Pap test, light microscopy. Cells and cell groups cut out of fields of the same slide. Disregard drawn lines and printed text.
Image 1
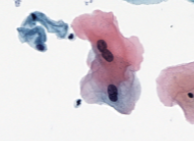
The finding here is atypical squamous cells of undetermined significance (ASC-US).
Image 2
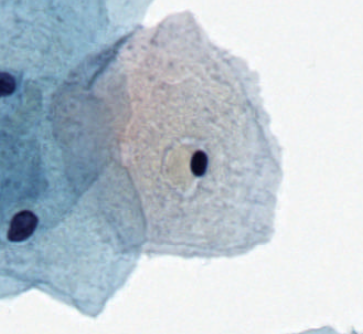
This shows intermediate squamous cell(s).
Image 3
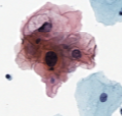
Read as atypical squamous cells of undetermined significance (ASC-US).
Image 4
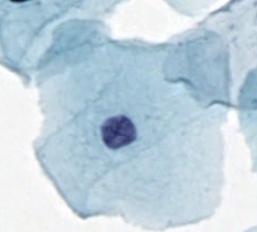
Interpretation: intermediate squamous cell(s).
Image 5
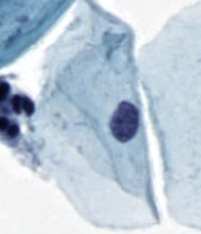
Intermediate squamous cell(s).
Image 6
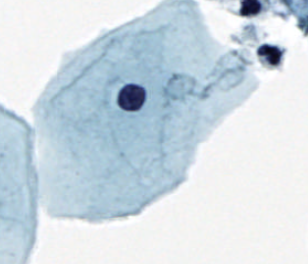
Intermediate squamous cell(s). Category: normal cellular component.